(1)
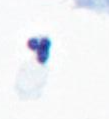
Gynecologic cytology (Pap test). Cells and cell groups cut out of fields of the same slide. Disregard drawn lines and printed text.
Interpretation: polymorphonuclear neutrophil(s).
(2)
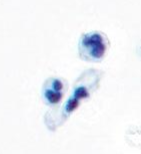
The finding here is polymorphonuclear neutrophil(s).
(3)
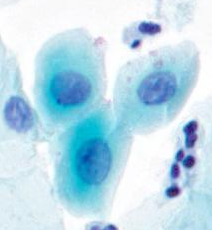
Squamous metaplasia.